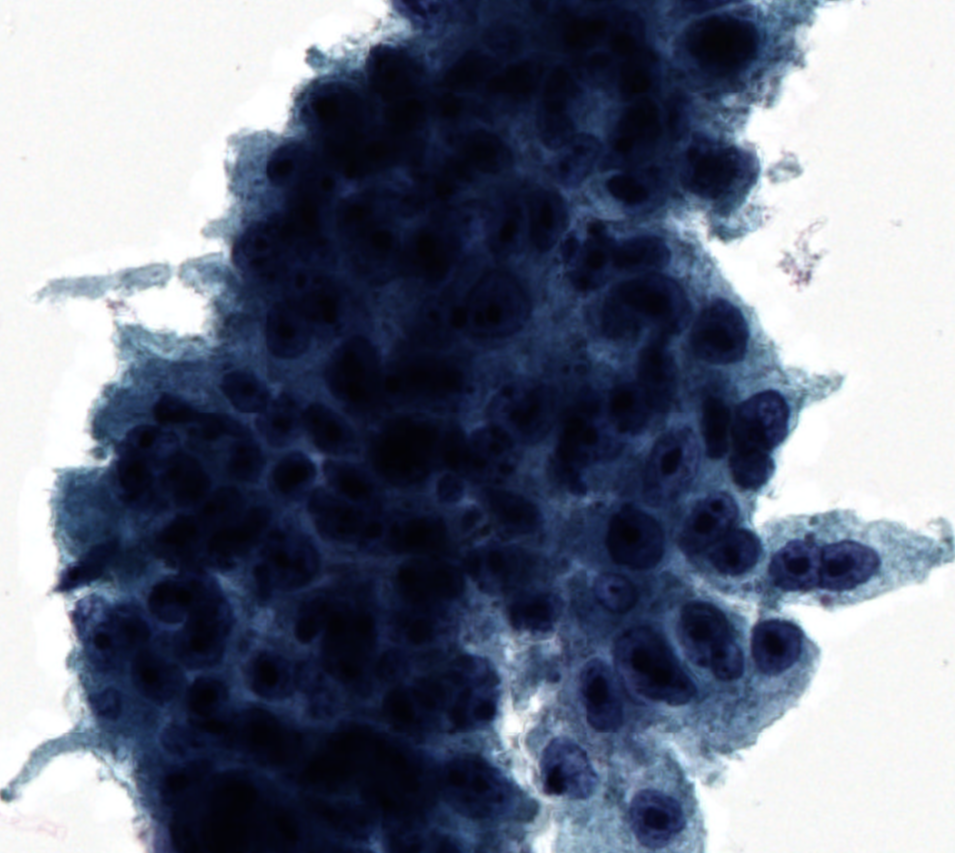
Gynecologic cytology (Pap test).
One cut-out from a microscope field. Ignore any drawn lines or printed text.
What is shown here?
Endocervical cell(s).